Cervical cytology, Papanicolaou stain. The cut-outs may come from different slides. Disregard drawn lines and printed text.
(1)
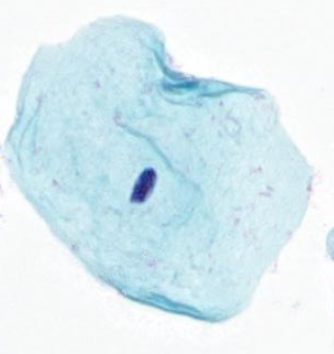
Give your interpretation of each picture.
Interpretation: superficial squamous cell(s).
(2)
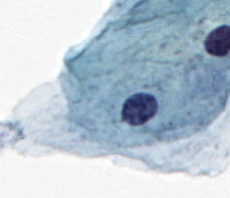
Seen here: intermediate squamous cell(s) (category: normal cellular component).
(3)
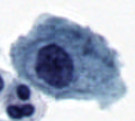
The finding here is parabasal cell(s).
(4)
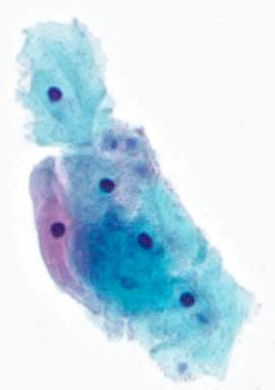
This shows Trichomonas vaginalis.
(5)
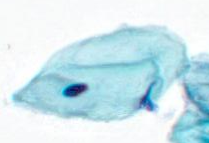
Seen here: superficial squamous cell(s) (category: normal cellular component).
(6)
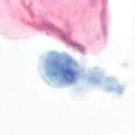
Trichomonas vaginalis.
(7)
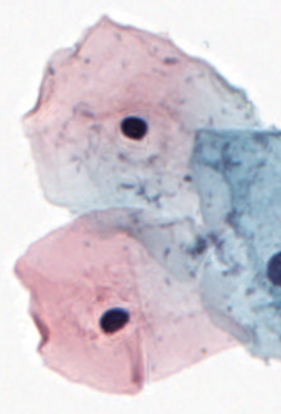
This shows superficial squamous cell(s).
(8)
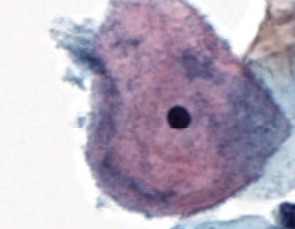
The finding here is shift in flora suggestive of bacterial vaginosis.